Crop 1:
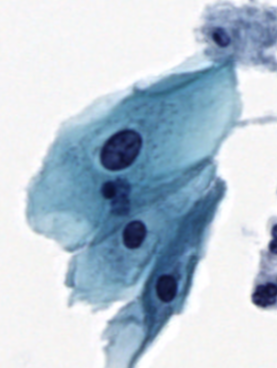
Papanicolaou-stained cervical cytology.
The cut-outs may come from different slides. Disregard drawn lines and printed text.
Read as intermediate squamous cell(s).
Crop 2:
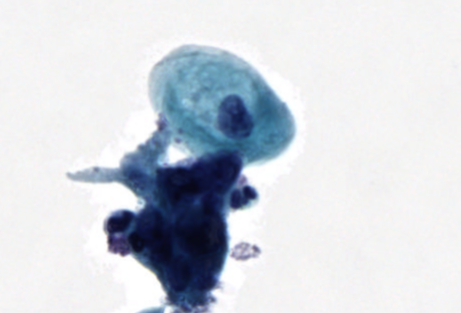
Seen here: squamous metaplasia (category: non-neoplastic finding).